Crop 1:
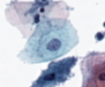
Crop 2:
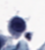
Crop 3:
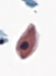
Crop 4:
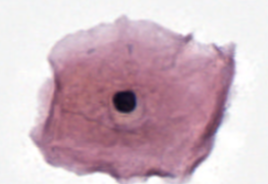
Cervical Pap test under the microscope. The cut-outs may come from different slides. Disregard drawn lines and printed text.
Crop 1: intermediate squamous cell(s)
Crop 2: cellular changes consistent with herpes simplex virus
Crop 3: keratotic change
Crop 4: superficial squamous cell(s)